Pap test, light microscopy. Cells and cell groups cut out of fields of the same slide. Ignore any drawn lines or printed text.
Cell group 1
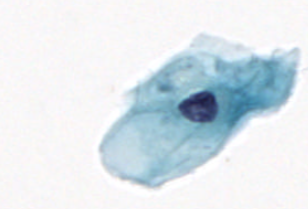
The finding here is intermediate squamous cell(s).
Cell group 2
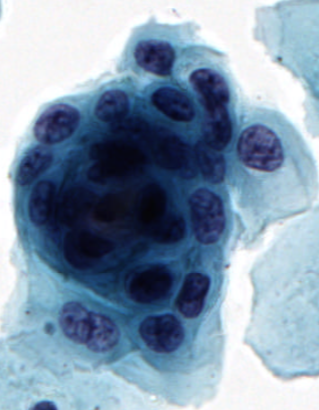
This shows LSIL.
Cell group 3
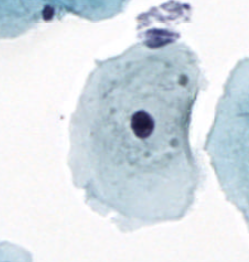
Superficial squamous cell(s). Category: normal cellular component.
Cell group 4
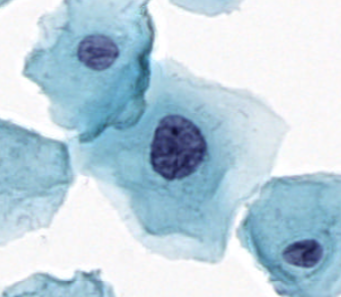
Read as ASC-US.